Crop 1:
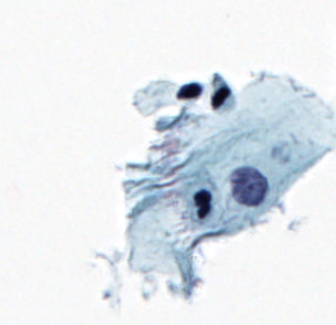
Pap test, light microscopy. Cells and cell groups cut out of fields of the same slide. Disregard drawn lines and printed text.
Finding: intermediate squamous cell(s)
Category: normal cellular component
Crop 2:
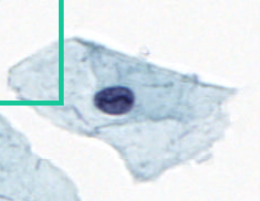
Finding: intermediate squamous cell(s)
Category: normal cellular component
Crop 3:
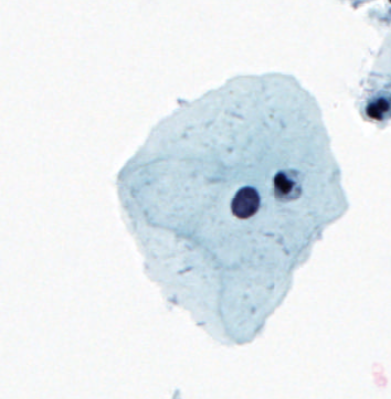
Finding: intermediate squamous cell(s)
Category: normal cellular component
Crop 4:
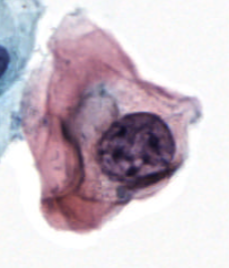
Finding: low-grade squamous intraepithelial lesion (LSIL)
Category: epithelial cell abnormality, squamous
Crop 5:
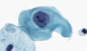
Finding: low-grade squamous intraepithelial lesion (LSIL)
Category: epithelial cell abnormality, squamous